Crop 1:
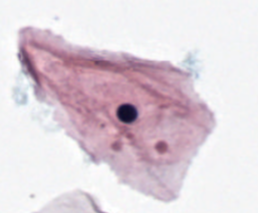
Cervical cytology, Papanicolaou stain.
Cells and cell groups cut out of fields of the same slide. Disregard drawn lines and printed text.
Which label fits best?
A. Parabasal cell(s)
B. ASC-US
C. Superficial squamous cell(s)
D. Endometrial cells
C. Superficial squamous cell(s)
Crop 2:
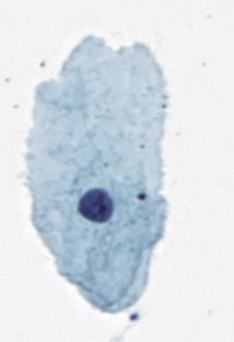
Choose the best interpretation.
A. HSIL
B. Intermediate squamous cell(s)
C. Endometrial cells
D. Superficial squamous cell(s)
B. Intermediate squamous cell(s)